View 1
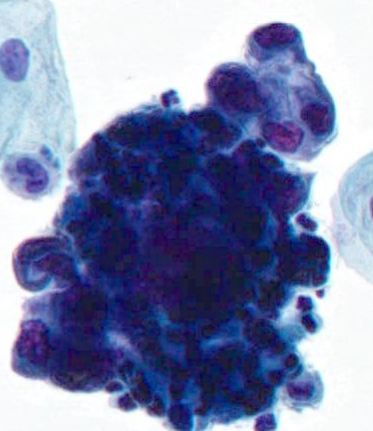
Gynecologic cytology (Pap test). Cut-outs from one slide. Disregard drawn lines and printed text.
This shows high-grade squamous intraepithelial lesion (HSIL).
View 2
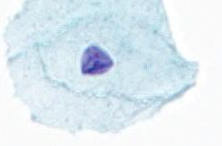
Intermediate squamous cell(s). Category: normal cellular component.
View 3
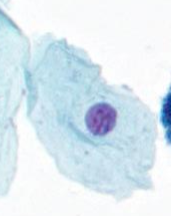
The finding here is intermediate squamous cell(s).